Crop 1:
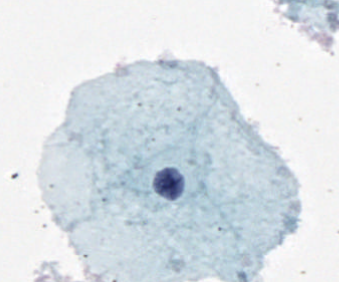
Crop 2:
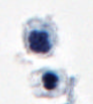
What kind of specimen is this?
Cervical cytology, Papanicolaou stain.
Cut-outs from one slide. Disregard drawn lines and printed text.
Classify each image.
Crop 1: intermediate squamous cell(s)
Crop 2: polymorphonuclear neutrophil(s)